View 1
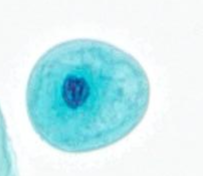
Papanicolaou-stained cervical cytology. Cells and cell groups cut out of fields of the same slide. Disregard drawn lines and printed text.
{"finding": "squamous metaplasia", "category": "non-neoplastic finding"}
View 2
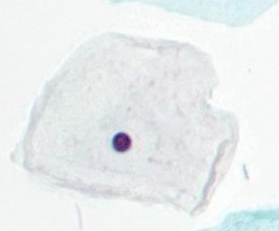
{"finding": "superficial squamous cell(s)", "category": "normal cellular component"}
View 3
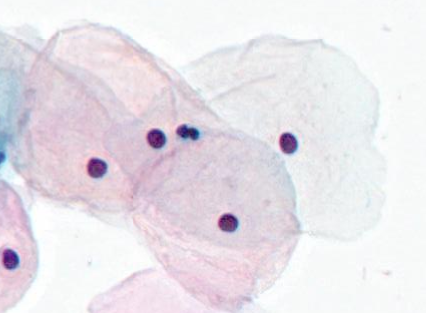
{"finding": "superficial squamous cell(s)", "category": "normal cellular component"}
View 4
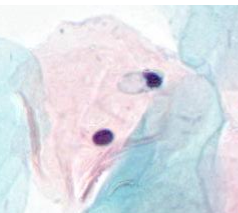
{"finding": "superficial squamous cell(s)", "category": "normal cellular component"}
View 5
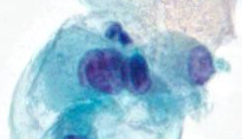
{"finding": "endocervical cell(s)", "category": "normal cellular component"}